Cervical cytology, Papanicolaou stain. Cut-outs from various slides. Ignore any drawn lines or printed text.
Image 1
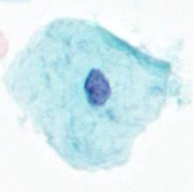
Intermediate squamous cell(s). Category: normal cellular component.
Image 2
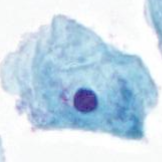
Intermediate squamous cell(s). Category: normal cellular component.
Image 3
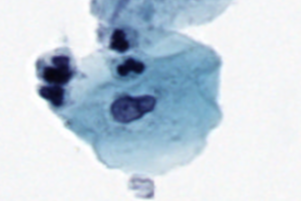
Seen here: intermediate squamous cell(s) (category: normal cellular component).
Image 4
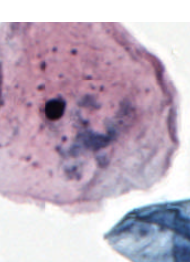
The finding here is superficial squamous cell(s).